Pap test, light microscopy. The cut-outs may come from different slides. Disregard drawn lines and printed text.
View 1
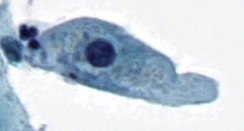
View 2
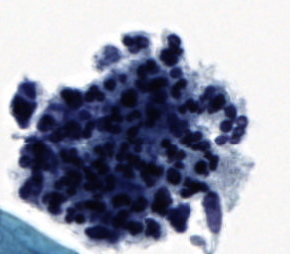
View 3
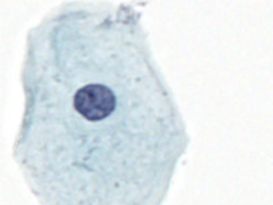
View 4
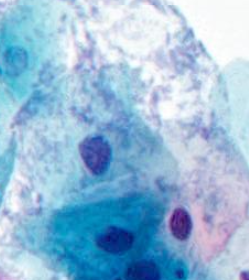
View 1: intermediate squamous cell(s)
View 2: polymorphonuclear neutrophil(s)
View 3: intermediate squamous cell(s)
View 4: Gardnerella vaginalis (shift in flora suggestive of bacterial vaginosis)